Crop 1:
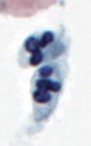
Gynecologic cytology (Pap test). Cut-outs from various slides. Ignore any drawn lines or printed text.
Finding: polymorphonuclear neutrophil(s)
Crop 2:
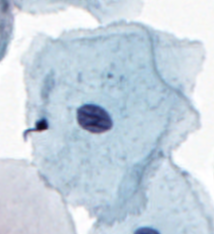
Finding: intermediate squamous cell(s)
Category: normal cellular component
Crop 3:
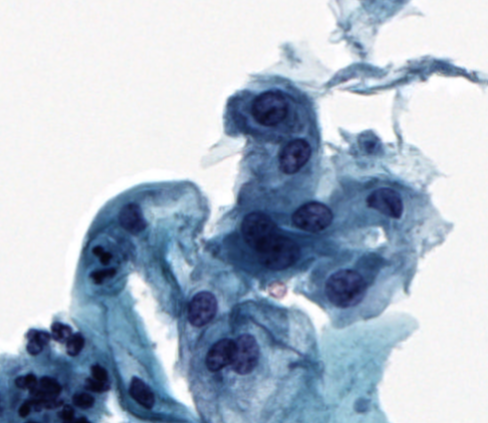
Finding: squamous cell(s) with repair
Category: non-neoplastic finding
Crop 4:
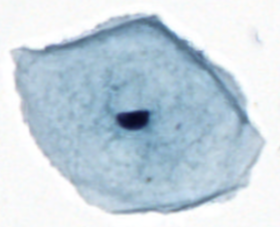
Finding: intermediate squamous cell(s)
Category: normal cellular component
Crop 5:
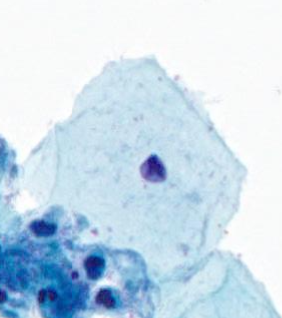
Finding: intermediate squamous cell(s)
Category: normal cellular component